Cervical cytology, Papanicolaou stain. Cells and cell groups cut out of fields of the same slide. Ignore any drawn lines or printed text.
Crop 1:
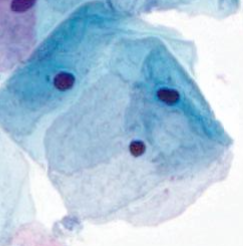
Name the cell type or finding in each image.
Seen here: superficial squamous cell(s) (category: normal cellular component).
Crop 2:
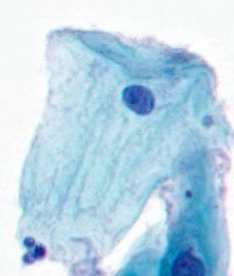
Intermediate squamous cell(s). Category: normal cellular component.
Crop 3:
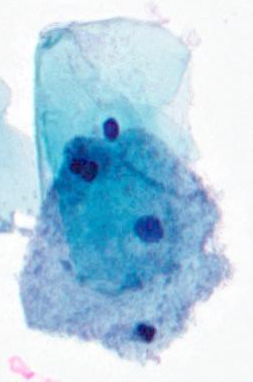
The finding here is Gardnerella vaginalis (shift in flora suggestive of bacterial vaginosis).
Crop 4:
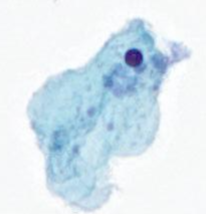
Read as intermediate squamous cell(s).
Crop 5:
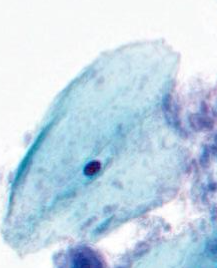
Seen here: superficial squamous cell(s) (category: normal cellular component).
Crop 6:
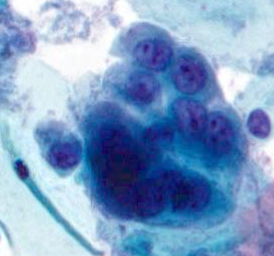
Endocervical cell(s). Category: normal cellular component.
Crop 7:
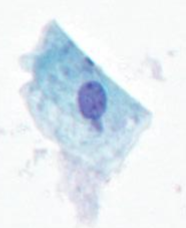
Seen here: intermediate squamous cell(s) (category: normal cellular component).
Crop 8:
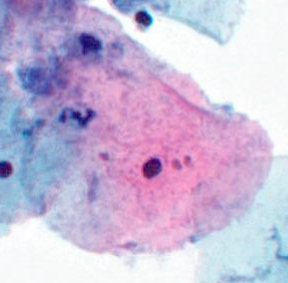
This shows superficial squamous cell(s).